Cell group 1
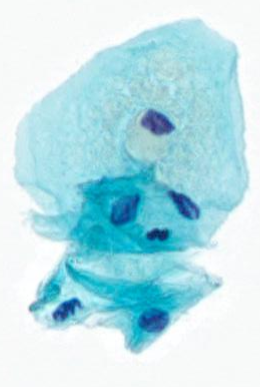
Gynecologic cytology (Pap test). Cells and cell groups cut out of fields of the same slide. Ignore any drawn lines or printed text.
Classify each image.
Seen here: intermediate squamous cell(s) (category: normal cellular component).
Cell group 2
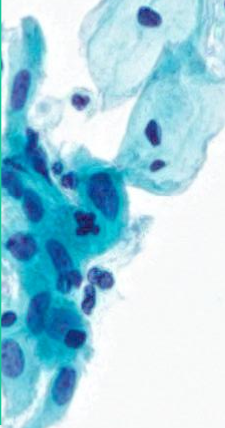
Read as squamous metaplasia.
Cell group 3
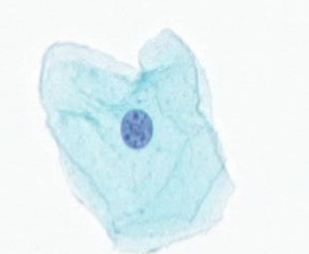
Seen here: intermediate squamous cell(s) (category: normal cellular component).
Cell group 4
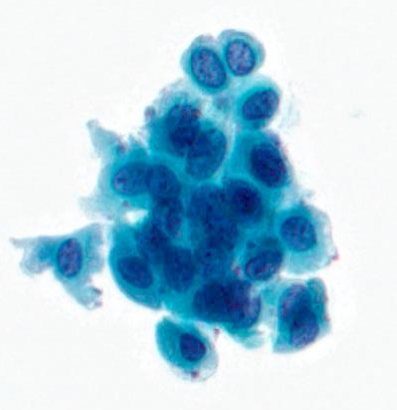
Interpretation: squamous metaplasia.
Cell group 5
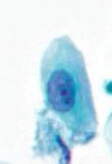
Squamous metaplasia.